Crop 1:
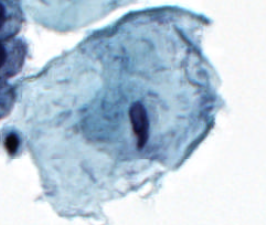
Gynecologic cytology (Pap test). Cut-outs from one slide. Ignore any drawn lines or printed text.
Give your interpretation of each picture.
Seen here: superficial squamous cell(s) (category: normal cellular component).
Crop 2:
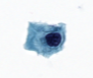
Interpretation: low-grade squamous intraepithelial lesion (LSIL).
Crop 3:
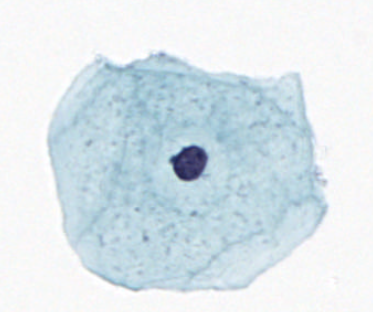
Interpretation: superficial squamous cell(s).